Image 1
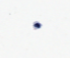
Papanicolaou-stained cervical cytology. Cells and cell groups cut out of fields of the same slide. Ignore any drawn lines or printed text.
Finding: neutrophil(s)
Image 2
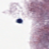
Finding: neutrophil(s)